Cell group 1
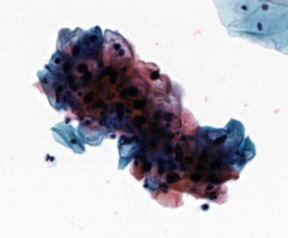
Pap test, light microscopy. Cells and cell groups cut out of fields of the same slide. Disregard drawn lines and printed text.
{"finding": "LSIL", "category": "epithelial cell abnormality, squamous"}
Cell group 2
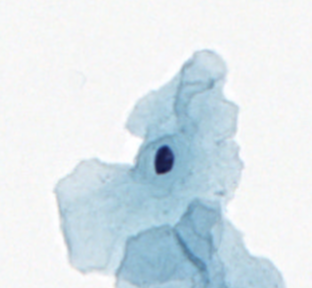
{"finding": "intermediate squamous cell(s)", "category": "normal cellular component"}